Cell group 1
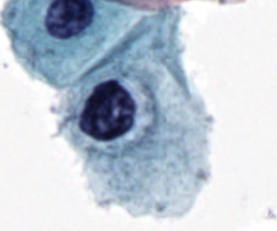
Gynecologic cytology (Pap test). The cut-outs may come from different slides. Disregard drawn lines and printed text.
Read as low-grade squamous intraepithelial lesion (LSIL).
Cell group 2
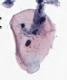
This shows superficial squamous cell(s).
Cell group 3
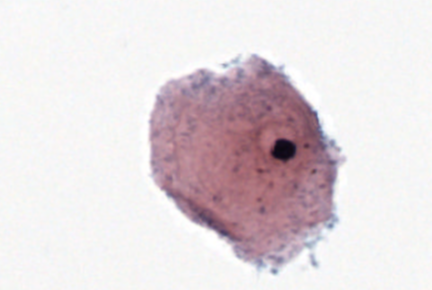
Interpretation: superficial squamous cell(s).
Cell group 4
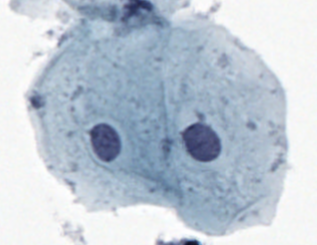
Seen here: intermediate squamous cell(s) (category: normal cellular component).
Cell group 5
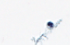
The finding here is polymorphonuclear neutrophil(s).